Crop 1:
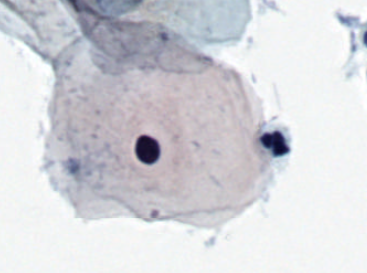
Cervical cytology, Papanicolaou stain.
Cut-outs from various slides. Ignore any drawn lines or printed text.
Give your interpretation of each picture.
Read as superficial squamous cell(s).
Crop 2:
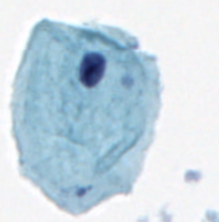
Intermediate squamous cell(s).
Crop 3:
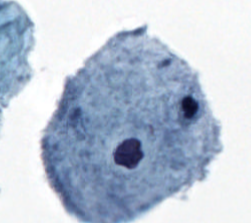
Read as superficial squamous cell(s).
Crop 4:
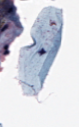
Intermediate squamous cell(s). Category: normal cellular component.
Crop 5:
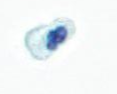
The finding here is neutrophil(s).
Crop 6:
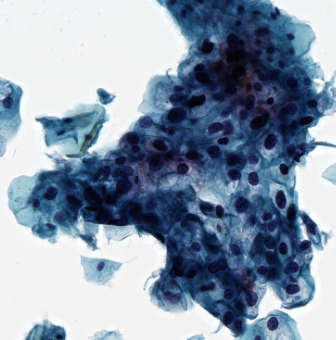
Seen here: LSIL (category: epithelial cell abnormality, squamous).
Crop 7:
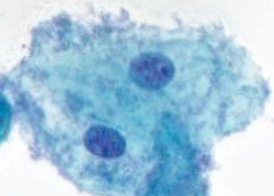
Seen here: atypical squamous cells of undetermined significance (ASC-US) (category: epithelial cell abnormality, squamous).
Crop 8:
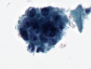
ASC-H. Category: epithelial cell abnormality, squamous.